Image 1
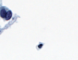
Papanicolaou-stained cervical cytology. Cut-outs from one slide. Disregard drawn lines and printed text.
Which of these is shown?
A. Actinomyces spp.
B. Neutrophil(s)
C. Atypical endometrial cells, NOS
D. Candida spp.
B. Neutrophil(s)
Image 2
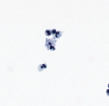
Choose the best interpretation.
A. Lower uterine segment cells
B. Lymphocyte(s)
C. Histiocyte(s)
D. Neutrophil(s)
D. Neutrophil(s)
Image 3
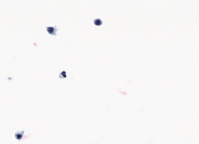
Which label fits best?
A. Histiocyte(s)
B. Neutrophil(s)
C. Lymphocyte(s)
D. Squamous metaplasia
B. Neutrophil(s)